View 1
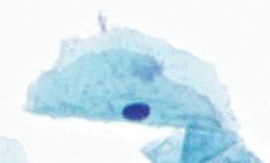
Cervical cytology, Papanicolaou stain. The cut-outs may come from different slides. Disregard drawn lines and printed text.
Seen here: intermediate squamous cell(s) (category: normal cellular component).
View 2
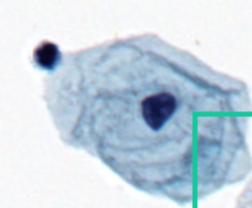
This shows intermediate squamous cell(s).